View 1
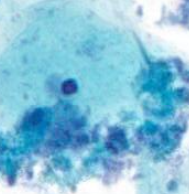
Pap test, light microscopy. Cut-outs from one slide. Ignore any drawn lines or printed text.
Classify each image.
This shows Gardnerella vaginalis.
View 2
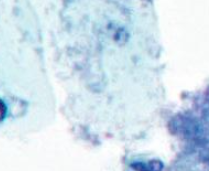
Interpretation: Gardnerella vaginalis.
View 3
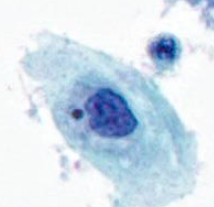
LSIL.
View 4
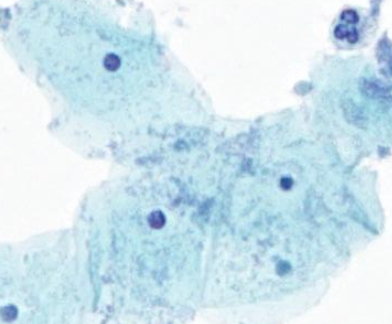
Gardnerella vaginalis. Category: organism.